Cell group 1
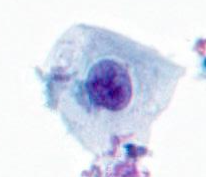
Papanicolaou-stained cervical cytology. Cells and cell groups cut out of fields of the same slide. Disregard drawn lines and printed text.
Finding: atypical squamous cells of undetermined significance (ASC-US)
Category: epithelial cell abnormality, squamous
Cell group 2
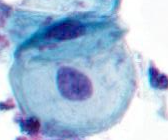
Finding: atypical squamous cells of undetermined significance (ASC-US)
Category: epithelial cell abnormality, squamous
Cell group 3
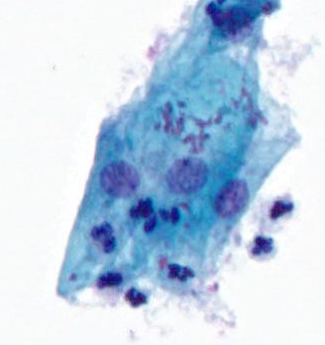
Finding: intermediate squamous cell(s)
Category: normal cellular component
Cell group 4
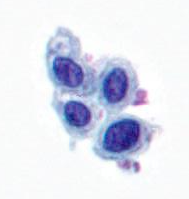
Finding: high-grade squamous intraepithelial lesion (HSIL)
Category: epithelial cell abnormality, squamous
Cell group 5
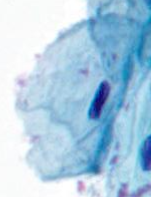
Finding: superficial squamous cell(s)
Category: normal cellular component
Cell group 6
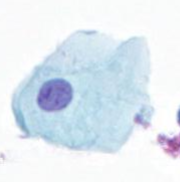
Finding: intermediate squamous cell(s)
Category: normal cellular component
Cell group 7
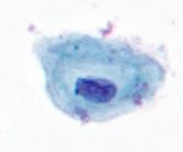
Finding: atypical squamous cells of undetermined significance (ASC-US)
Category: epithelial cell abnormality, squamous
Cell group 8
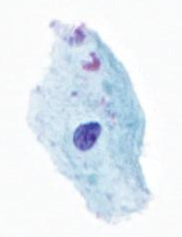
Finding: intermediate squamous cell(s)
Category: normal cellular component